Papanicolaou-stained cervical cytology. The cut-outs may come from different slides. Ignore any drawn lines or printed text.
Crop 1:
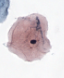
Finding: superficial squamous cell(s)
Category: normal cellular component
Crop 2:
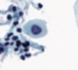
Finding: LSIL
Category: epithelial cell abnormality, squamous
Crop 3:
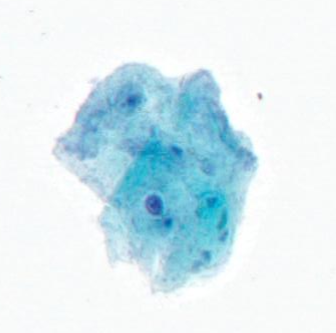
Finding: Trichomonas vaginalis
Category: organism